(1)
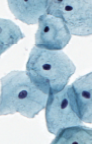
Cervical Pap test under the microscope.
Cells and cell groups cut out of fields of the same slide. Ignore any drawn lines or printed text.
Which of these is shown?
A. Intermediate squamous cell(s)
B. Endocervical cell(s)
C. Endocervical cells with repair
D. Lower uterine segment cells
A. Intermediate squamous cell(s)
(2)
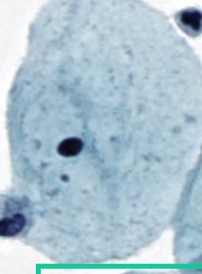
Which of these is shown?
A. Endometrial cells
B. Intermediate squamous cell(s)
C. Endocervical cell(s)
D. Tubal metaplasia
B. Intermediate squamous cell(s)